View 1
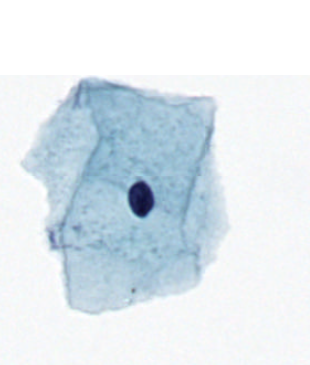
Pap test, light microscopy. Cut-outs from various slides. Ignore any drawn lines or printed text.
Intermediate squamous cell(s).
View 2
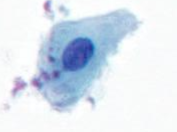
Seen here: parabasal cell(s) (category: normal cellular component).
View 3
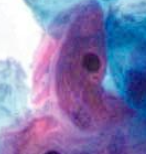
Read as superficial squamous cell(s).
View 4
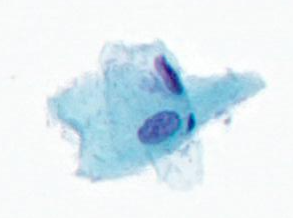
Intermediate squamous cell(s).
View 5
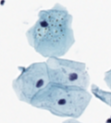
Superficial squamous cell(s).
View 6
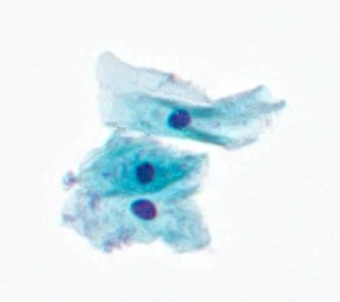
Seen here: intermediate squamous cell(s) (category: normal cellular component).
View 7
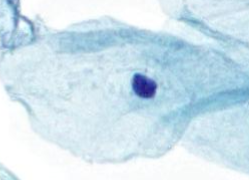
The finding here is intermediate squamous cell(s).
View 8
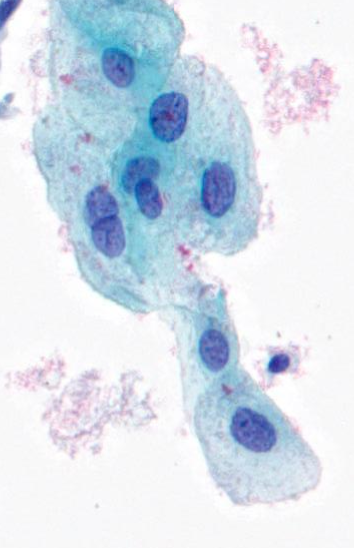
LSIL. Category: epithelial cell abnormality, squamous.